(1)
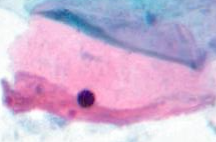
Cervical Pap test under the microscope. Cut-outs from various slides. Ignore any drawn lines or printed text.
This shows superficial squamous cell(s).
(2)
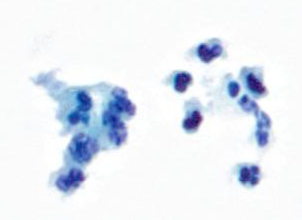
Neutrophil(s).
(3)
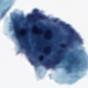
Shift in flora suggestive of bacterial vaginosis.
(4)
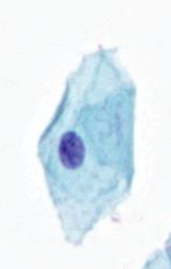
Intermediate squamous cell(s).